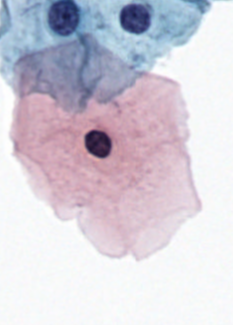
Cervical cytology, Papanicolaou stain.
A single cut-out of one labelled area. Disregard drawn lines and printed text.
Interpretation: superficial squamous cell(s).